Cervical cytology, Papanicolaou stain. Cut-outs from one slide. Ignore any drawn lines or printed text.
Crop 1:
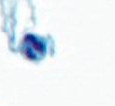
This shows neutrophil(s).
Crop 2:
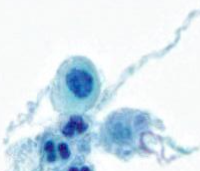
The finding here is parabasal cell(s).
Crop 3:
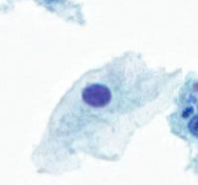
Interpretation: intermediate squamous cell(s).
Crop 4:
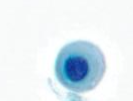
Parabasal cell(s). Category: normal cellular component.
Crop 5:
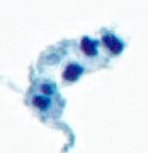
Neutrophil(s).
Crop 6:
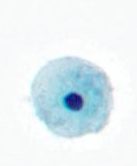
Interpretation: superficial squamous cell(s).